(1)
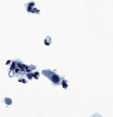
Cervical Pap test under the microscope.
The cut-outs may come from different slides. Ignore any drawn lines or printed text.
This shows neutrophil(s).
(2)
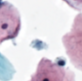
Interpretation: Trichomonas vaginalis.
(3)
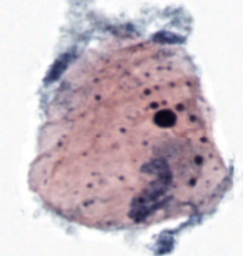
Superficial squamous cell(s).
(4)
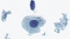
Parabasal cell(s). Category: normal cellular component.